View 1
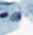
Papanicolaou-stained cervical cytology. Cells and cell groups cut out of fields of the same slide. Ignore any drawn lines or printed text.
Trichomonas vaginalis. Category: organism.
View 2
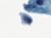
Read as Trichomonas vaginalis.
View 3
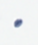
Trichomonas vaginalis. Category: organism.